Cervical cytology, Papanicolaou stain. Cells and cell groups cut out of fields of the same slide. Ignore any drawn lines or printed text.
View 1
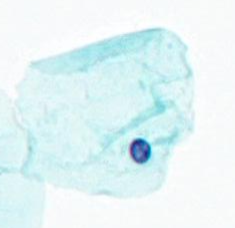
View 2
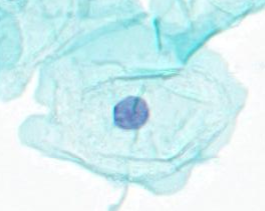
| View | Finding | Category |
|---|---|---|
| 1 | superficial squamous cell(s) | normal cellular component |
| 2 | intermediate squamous cell(s) | normal cellular component |